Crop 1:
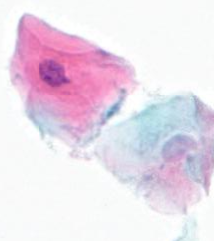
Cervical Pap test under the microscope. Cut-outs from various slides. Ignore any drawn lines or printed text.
Seen here: superficial squamous cell(s) (category: normal cellular component).
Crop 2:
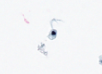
The finding here is neutrophil(s).
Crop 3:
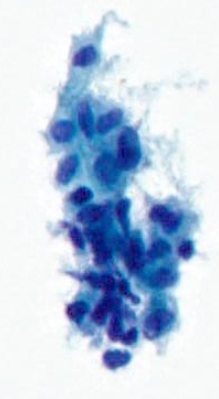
Read as parabasal cell(s).
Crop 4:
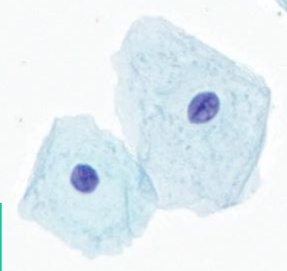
The finding here is intermediate squamous cell(s).
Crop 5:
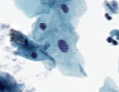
This shows intermediate squamous cell(s).